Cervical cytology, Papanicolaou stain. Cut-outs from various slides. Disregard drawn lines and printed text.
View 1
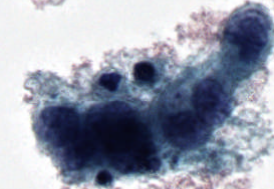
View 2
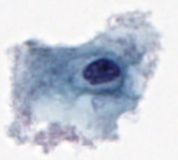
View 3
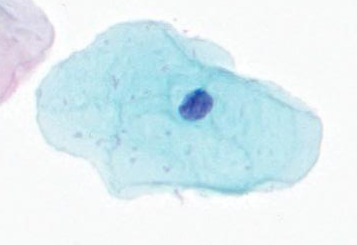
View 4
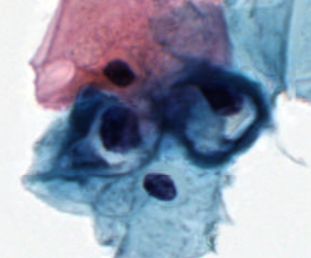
View 1: adenocarcinoma, NOS
View 2: intermediate squamous cell(s)
View 3: intermediate squamous cell(s)
View 4: low-grade squamous intraepithelial lesion (LSIL)